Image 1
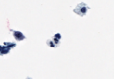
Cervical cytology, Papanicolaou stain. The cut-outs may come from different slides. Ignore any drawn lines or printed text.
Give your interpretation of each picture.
Polymorphonuclear neutrophil(s).
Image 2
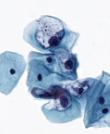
This shows LSIL.
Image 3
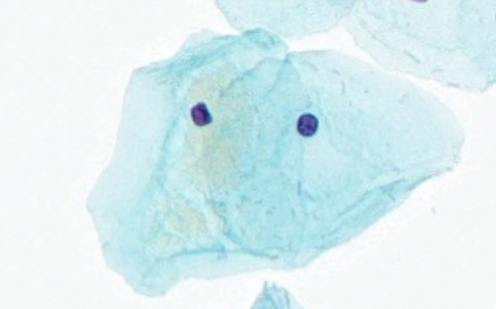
The finding here is superficial squamous cell(s).
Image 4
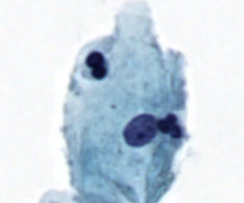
Intermediate squamous cell(s). Category: normal cellular component.
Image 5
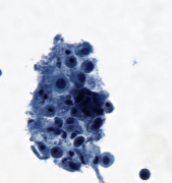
Interpretation: parabasal cell(s).
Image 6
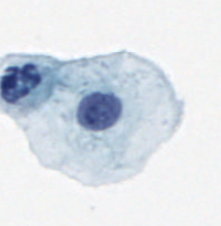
Intermediate squamous cell(s).